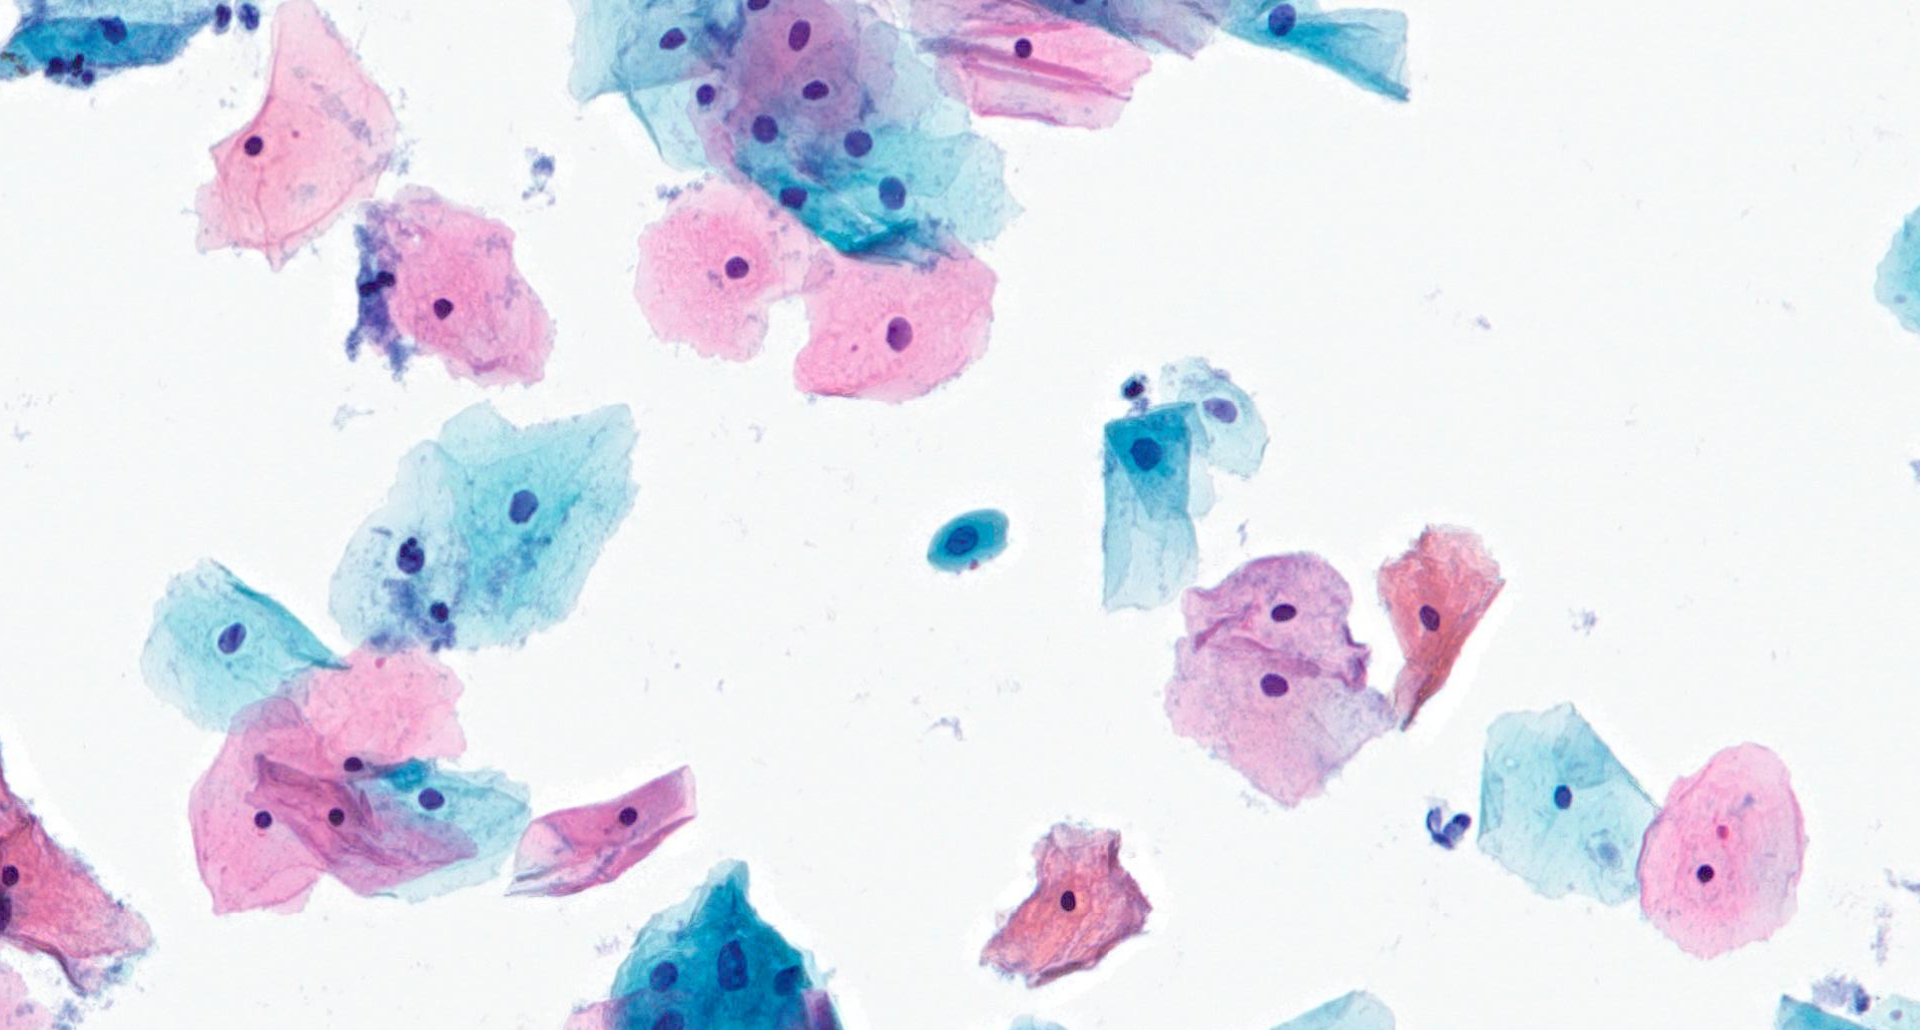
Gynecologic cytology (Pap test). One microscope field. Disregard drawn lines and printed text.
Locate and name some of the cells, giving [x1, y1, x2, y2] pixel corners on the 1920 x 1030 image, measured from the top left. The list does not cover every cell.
Intermediate squamous cell(s) at [115, 543, 343, 735]
Superficial squamous cell(s) at [149, 2, 568, 392]
Intermediate squamous cell(s) at [327, 401, 656, 665]
Superficial squamous cell(s) at [503, 739, 711, 906]
Superficial squamous cell(s) at [559, 4, 1031, 415]
Superficial squamous cell(s) at [950, 794, 1159, 1006]
Intermediate squamous cell(s) at [1078, 338, 1279, 622]
Superficial squamous cell(s) at [1466, 676, 1818, 967]